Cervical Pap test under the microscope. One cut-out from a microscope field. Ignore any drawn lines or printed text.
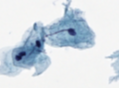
Finding: Candida spp.
Category: organism